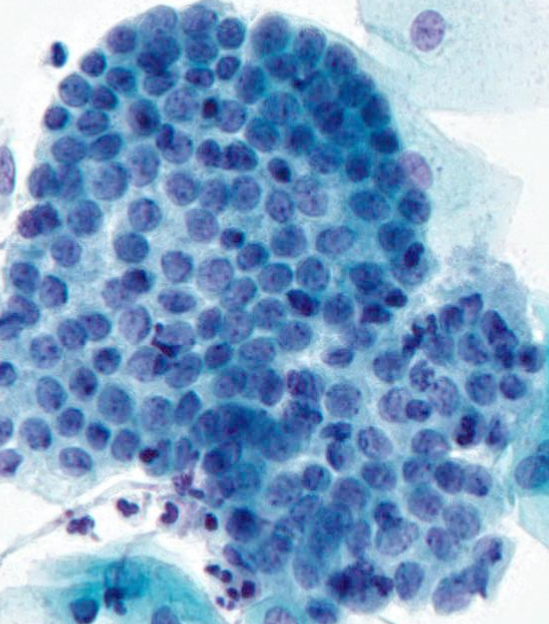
Pap test, light microscopy.
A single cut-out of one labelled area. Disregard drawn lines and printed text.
This shows endocervical glandular cell(s).